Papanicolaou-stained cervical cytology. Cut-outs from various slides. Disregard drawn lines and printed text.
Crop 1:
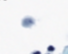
Seen here: Trichomonas vaginalis (category: organism).
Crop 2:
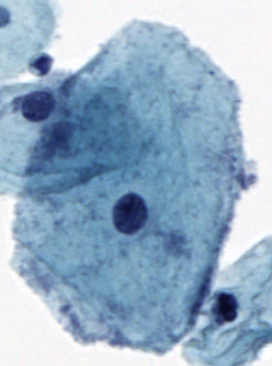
This shows Gardnerella vaginalis.
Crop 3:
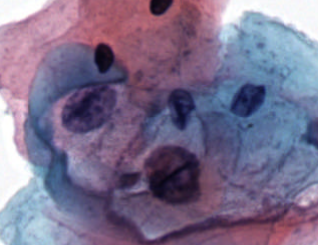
Interpretation: low-grade squamous intraepithelial lesion (LSIL).
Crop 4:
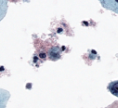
Seen here: Trichomonas vaginalis (category: organism).
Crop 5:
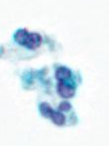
This shows polymorphonuclear neutrophil(s).
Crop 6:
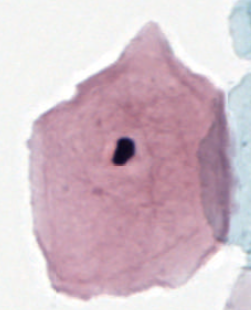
Superficial squamous cell(s). Category: normal cellular component.
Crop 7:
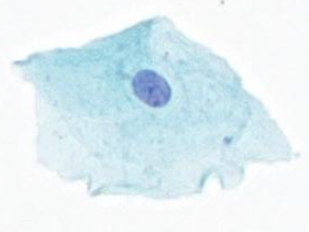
This shows intermediate squamous cell(s).
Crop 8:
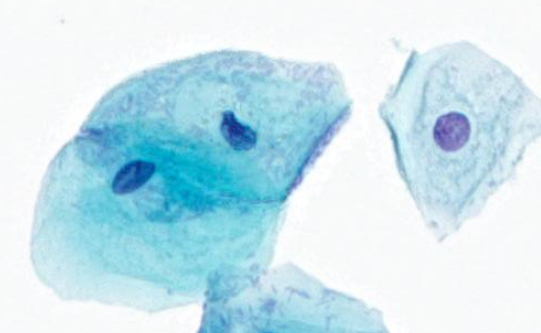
Interpretation: intermediate squamous cell(s).